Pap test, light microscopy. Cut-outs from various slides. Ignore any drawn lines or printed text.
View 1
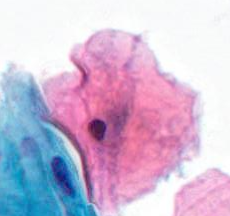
Finding: superficial squamous cell(s)
Category: normal cellular component
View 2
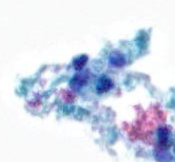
Finding: polymorphonuclear neutrophil(s)
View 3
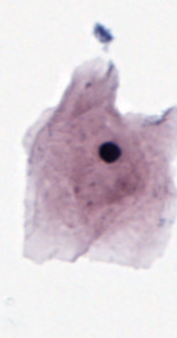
Finding: superficial squamous cell(s)
Category: normal cellular component
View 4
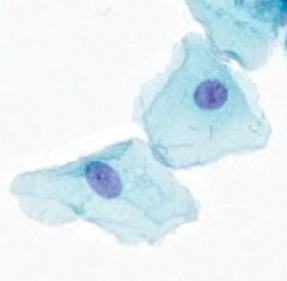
Finding: intermediate squamous cell(s)
Category: normal cellular component
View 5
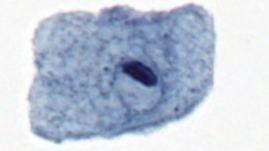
Finding: superficial squamous cell(s)
Category: normal cellular component